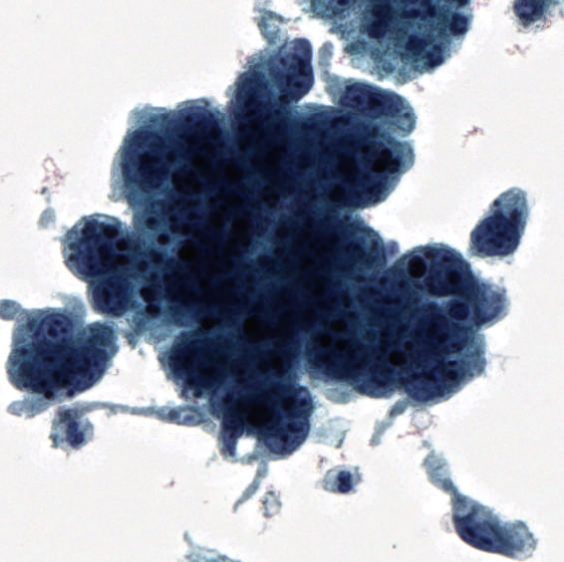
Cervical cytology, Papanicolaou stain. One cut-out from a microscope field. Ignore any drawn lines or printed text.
{"finding": "HSIL", "category": "epithelial cell abnormality, squamous"}